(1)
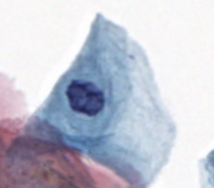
Gynecologic cytology (Pap test).
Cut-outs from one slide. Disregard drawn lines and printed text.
Intermediate squamous cell(s).
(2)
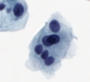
The finding here is ASC-H.
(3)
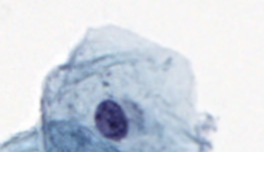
Read as intermediate squamous cell(s).
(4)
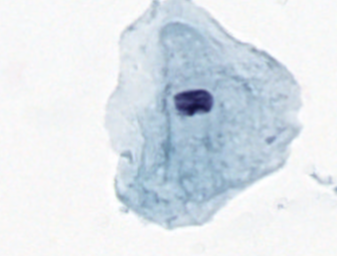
This shows intermediate squamous cell(s).